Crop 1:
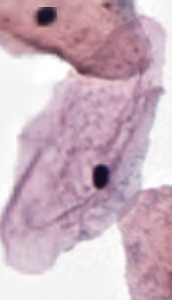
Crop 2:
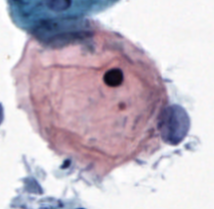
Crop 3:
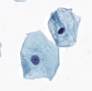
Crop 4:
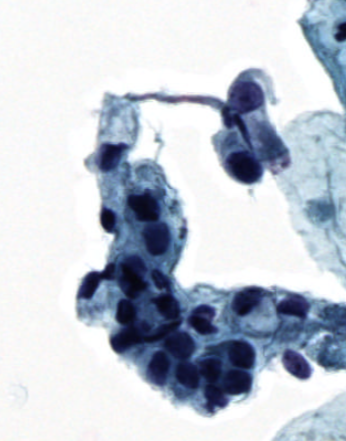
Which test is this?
Gynecologic cytology (Pap test).
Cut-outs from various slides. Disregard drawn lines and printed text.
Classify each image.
Crop 1: superficial squamous cell(s)
Crop 2: superficial squamous cell(s)
Crop 3: intermediate squamous cell(s)
Crop 4: endocervical glandular cell(s)